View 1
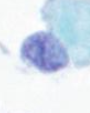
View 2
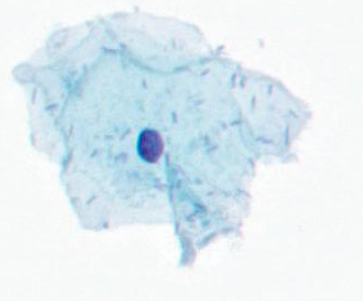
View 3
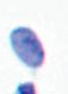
Cervical cytology, Papanicolaou stain.
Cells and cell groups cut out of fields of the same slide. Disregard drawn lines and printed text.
View 1: lymphocyte(s)
View 2: intermediate squamous cell(s)
View 3: lymphocyte(s)